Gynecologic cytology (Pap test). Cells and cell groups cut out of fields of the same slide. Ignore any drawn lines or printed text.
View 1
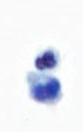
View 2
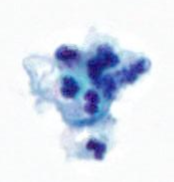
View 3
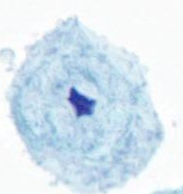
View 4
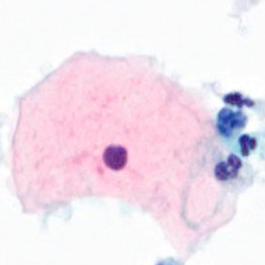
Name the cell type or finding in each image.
View 1: neutrophil(s)
View 2: neutrophil(s)
View 3: intermediate squamous cell(s)
View 4: superficial squamous cell(s)